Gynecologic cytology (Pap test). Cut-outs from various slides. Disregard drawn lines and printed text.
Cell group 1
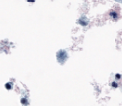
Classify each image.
This shows Trichomonas vaginalis.
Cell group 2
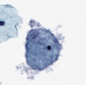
Interpretation: shift in flora suggestive of bacterial vaginosis.
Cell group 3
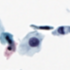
Seen here: ASC-US (category: epithelial cell abnormality, squamous).
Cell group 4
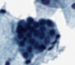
Read as parabasal cell(s).
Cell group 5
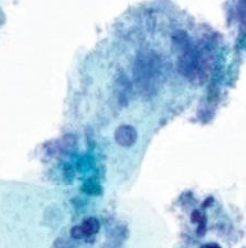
Read as shift in flora suggestive of bacterial vaginosis.